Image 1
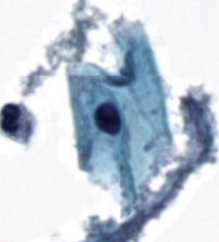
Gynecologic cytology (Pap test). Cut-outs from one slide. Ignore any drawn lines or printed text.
This shows superficial squamous cell(s).
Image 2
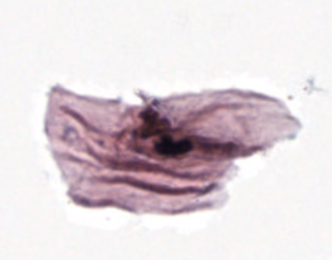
Superficial squamous cell(s). Category: normal cellular component.
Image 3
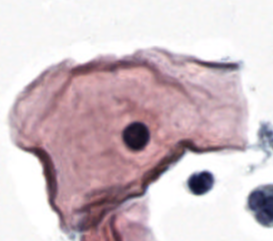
Read as superficial squamous cell(s).
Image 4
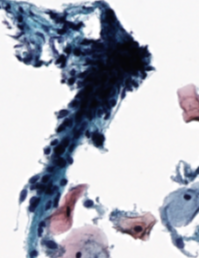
Endocervical glandular cell(s).
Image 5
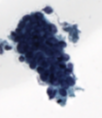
Read as endocervical glandular cell(s).